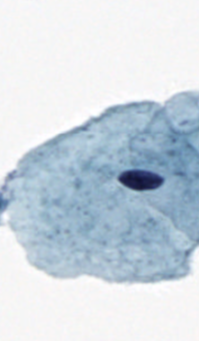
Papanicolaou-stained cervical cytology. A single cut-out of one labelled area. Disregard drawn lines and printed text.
The finding here is intermediate squamous cell(s).